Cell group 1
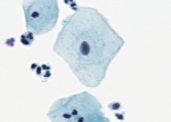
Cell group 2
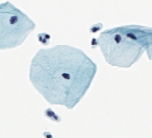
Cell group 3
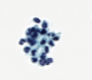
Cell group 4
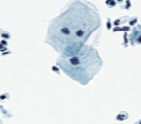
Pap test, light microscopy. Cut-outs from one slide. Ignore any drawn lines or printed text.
{"cell_group_1": "intermediate squamous cell(s)", "cell_group_2": "intermediate squamous cell(s)", "cell_group_3": "neutrophil(s)", "cell_group_4": "intermediate squamous cell(s)"}